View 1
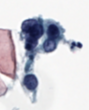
Cervical Pap test under the microscope.
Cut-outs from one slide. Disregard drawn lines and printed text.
Endometrial cells.
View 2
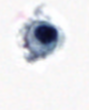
The finding here is lymphocyte(s).
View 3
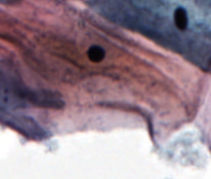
Superficial squamous cell(s).
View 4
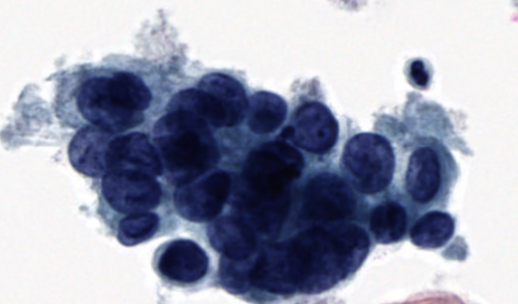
Read as endometrial cells.
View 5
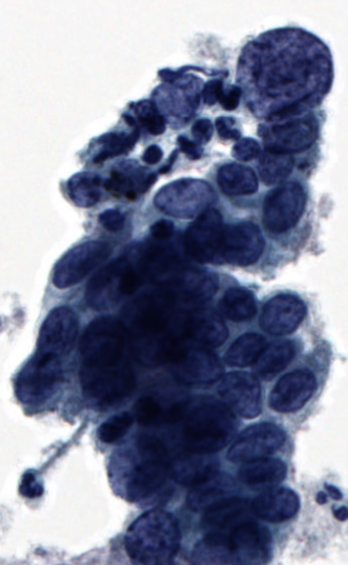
Read as high-grade squamous intraepithelial lesion (HSIL).
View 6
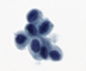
The finding here is high-grade squamous intraepithelial lesion (HSIL).
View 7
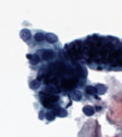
Read as endometrial cells.
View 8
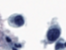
This shows high-grade squamous intraepithelial lesion (HSIL).